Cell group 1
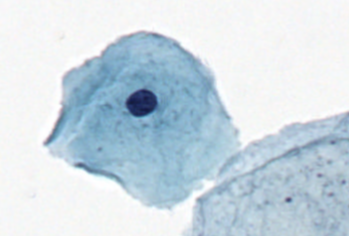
Cervical cytology, Papanicolaou stain.
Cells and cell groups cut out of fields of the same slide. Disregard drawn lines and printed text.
{"finding": "intermediate squamous cell(s)", "category": "normal cellular component"}
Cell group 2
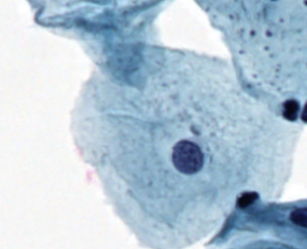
{"finding": "intermediate squamous cell(s)", "category": "normal cellular component"}
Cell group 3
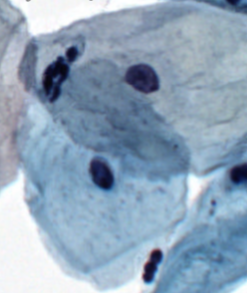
{"finding": "intermediate squamous cell(s)", "category": "normal cellular component"}
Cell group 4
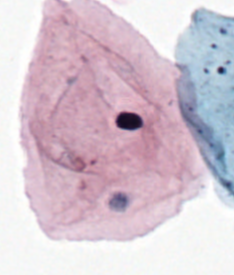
{"finding": "superficial squamous cell(s)", "category": "normal cellular component"}
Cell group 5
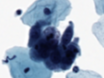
{"finding": "atypical glandular cells, favor neoplastic", "category": "epithelial cell abnormality, glandular"}